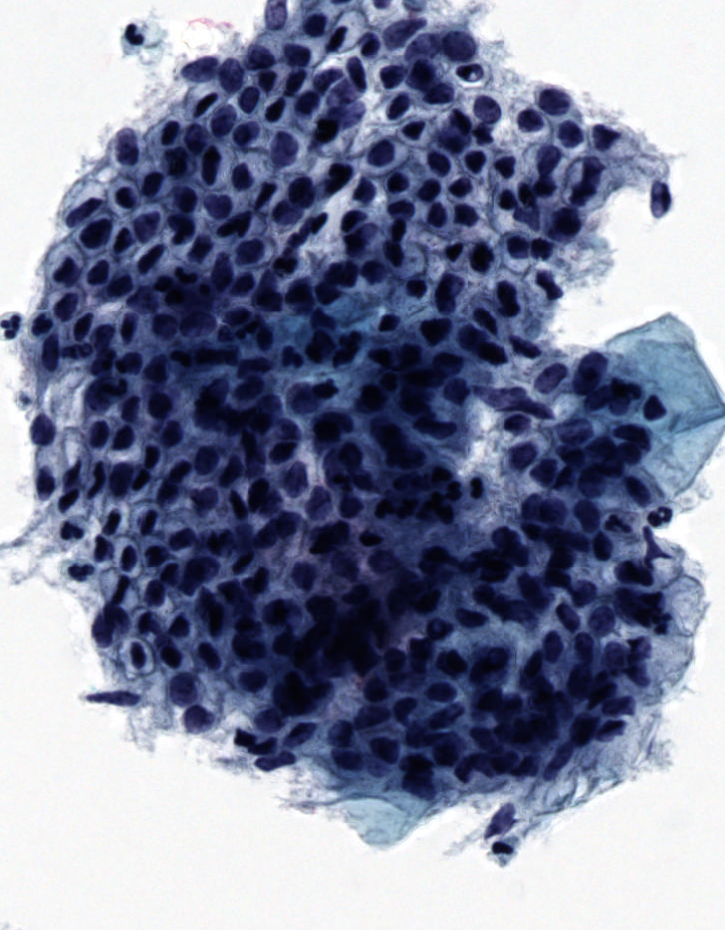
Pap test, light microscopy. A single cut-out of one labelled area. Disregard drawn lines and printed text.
Finding: endocervical glandular cell(s)
Category: normal cellular component